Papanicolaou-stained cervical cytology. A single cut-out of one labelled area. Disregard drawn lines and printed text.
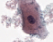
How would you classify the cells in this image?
This shows atypical squamous cells of undetermined significance (ASC-US).